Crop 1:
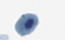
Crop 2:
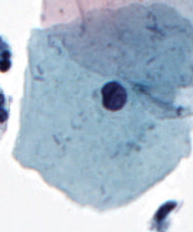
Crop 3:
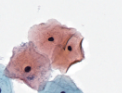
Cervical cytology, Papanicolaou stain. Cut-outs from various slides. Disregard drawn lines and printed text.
Crop 1: parabasal cell(s)
Crop 2: superficial squamous cell(s)
Crop 3: superficial squamous cell(s)